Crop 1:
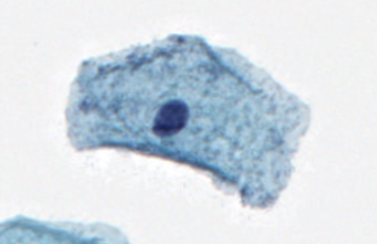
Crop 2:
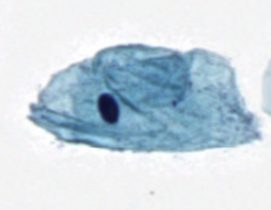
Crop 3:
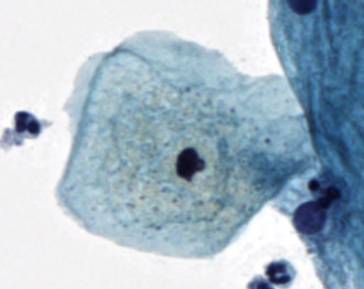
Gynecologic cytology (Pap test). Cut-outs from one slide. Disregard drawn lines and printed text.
Crop 1: intermediate squamous cell(s)
Crop 2: superficial squamous cell(s)
Crop 3: superficial squamous cell(s)